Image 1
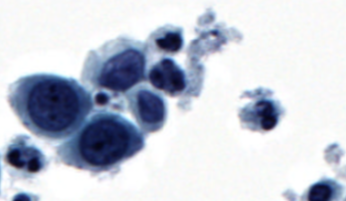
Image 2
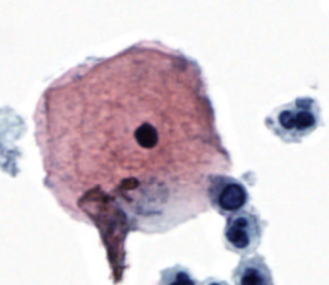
Gynecologic cytology (Pap test).
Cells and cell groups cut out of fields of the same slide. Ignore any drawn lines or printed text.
Image 1: high-grade squamous intraepithelial lesion (HSIL)
Image 2: superficial squamous cell(s)